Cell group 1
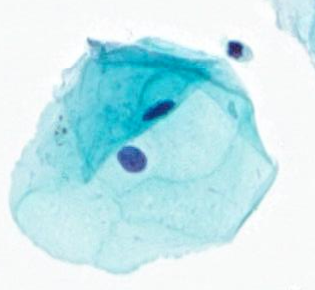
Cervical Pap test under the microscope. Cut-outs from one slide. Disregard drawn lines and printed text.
Finding: superficial squamous cell(s)
Category: normal cellular component
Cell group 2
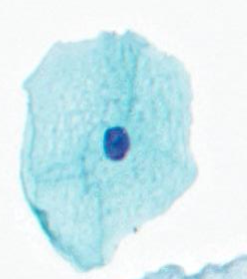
Finding: intermediate squamous cell(s)
Category: normal cellular component
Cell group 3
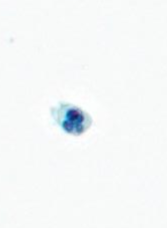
Finding: neutrophil(s)
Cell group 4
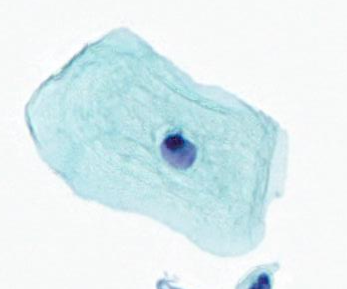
Finding: intermediate squamous cell(s)
Category: normal cellular component
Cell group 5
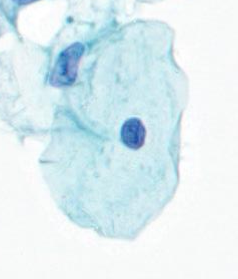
Finding: intermediate squamous cell(s)
Category: normal cellular component